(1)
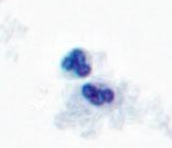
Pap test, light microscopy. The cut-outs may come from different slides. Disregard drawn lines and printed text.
{"finding": "neutrophil(s)"}
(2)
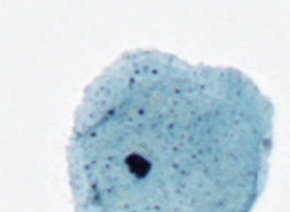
{"finding": "superficial squamous cell(s)", "category": "normal cellular component"}
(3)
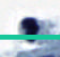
{"finding": "neutrophil(s)"}
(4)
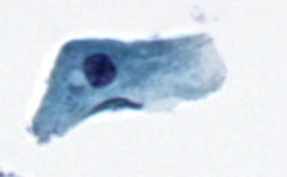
{"finding": "ASC-US", "category": "epithelial cell abnormality, squamous"}
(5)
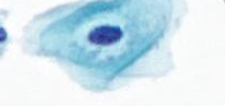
{"finding": "ASC-US", "category": "epithelial cell abnormality, squamous"}
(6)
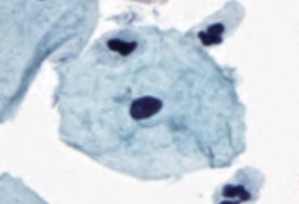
{"finding": "superficial squamous cell(s)", "category": "normal cellular component"}
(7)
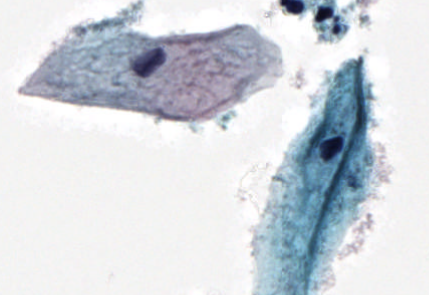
{"finding": "superficial squamous cell(s)", "category": "normal cellular component"}
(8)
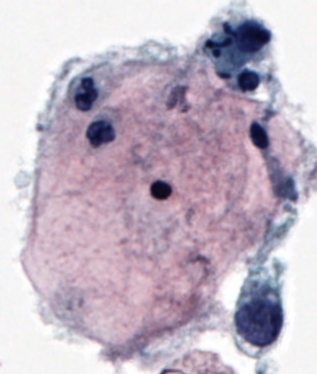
{"finding": "superficial squamous cell(s)", "category": "normal cellular component"}